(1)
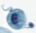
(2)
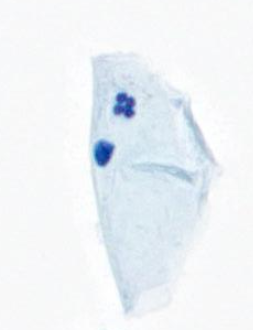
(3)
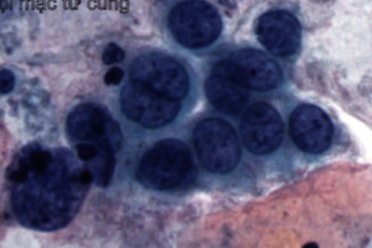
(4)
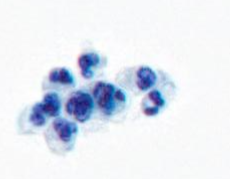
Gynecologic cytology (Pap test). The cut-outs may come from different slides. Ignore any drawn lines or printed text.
Image 1: parabasal cell(s)
Image 2: superficial squamous cell(s)
Image 3: endometrial cells
Image 4: neutrophil(s)